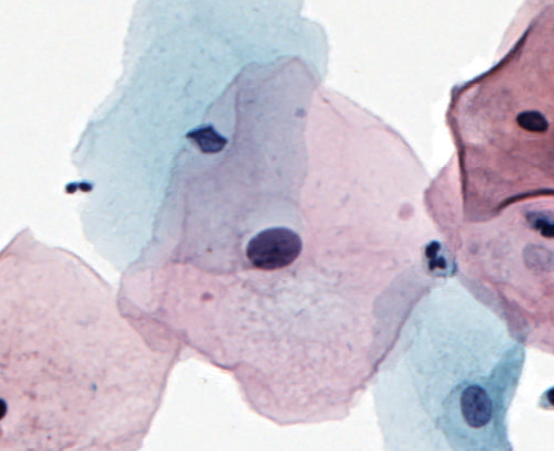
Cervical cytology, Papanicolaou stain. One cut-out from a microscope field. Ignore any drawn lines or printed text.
Read as intermediate squamous cell(s).